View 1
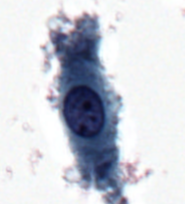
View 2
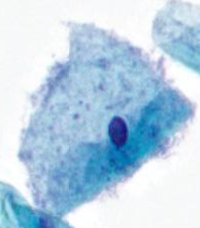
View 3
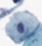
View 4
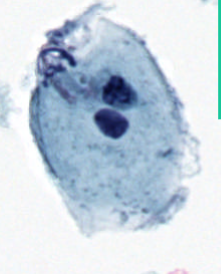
Papanicolaou-stained cervical cytology.
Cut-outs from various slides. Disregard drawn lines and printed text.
{"view_1": "squamous cell(s) with repair", "view_2": "intermediate squamous cell(s)", "view_3": "intermediate squamous cell(s)", "view_4": "intermediate squamous cell(s)"}